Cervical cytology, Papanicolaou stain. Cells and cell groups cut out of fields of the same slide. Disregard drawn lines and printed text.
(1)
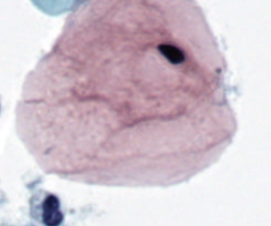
Superficial squamous cell(s). Category: normal cellular component.
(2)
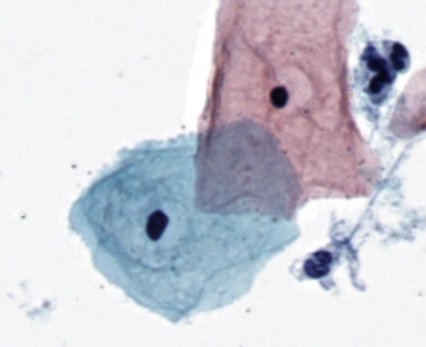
Seen here: superficial squamous cell(s) (category: normal cellular component).
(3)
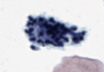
Seen here: endocervical cell(s) (category: normal cellular component).
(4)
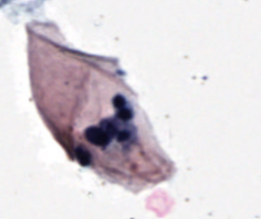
The finding here is superficial squamous cell(s).
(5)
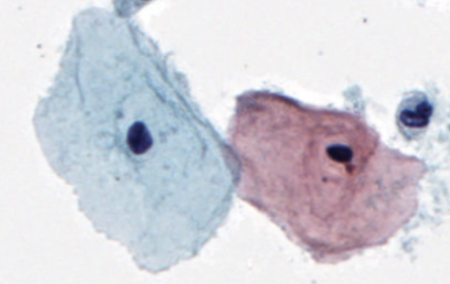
Superficial squamous cell(s). Category: normal cellular component.
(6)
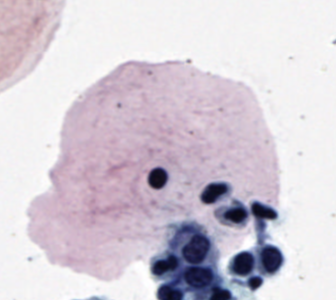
Interpretation: superficial squamous cell(s).